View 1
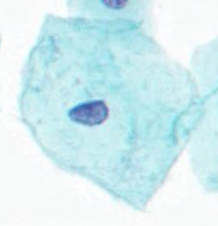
Papanicolaou-stained cervical cytology.
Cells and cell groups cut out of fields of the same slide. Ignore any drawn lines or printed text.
Intermediate squamous cell(s).
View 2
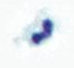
Read as neutrophil(s).
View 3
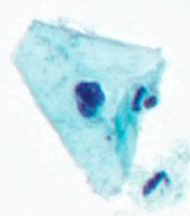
Read as intermediate squamous cell(s).
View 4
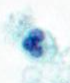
Neutrophil(s).
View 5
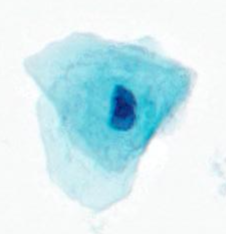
This shows intermediate squamous cell(s).